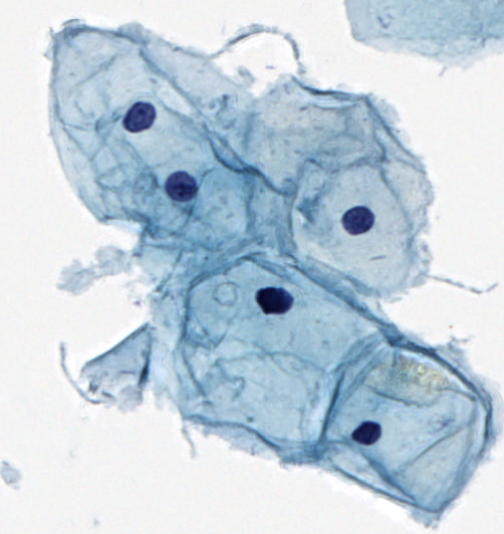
Gynecologic cytology (Pap test).
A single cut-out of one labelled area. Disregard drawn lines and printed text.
Finding: intermediate squamous cell(s)
Category: normal cellular component